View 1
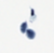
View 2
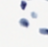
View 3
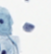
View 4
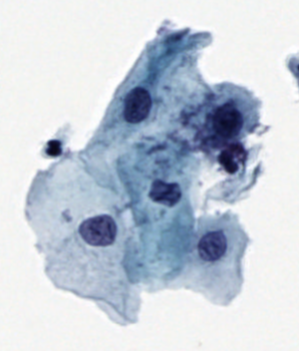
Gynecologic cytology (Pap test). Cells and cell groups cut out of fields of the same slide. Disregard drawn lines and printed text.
View 1: Trichomonas vaginalis
View 2: Trichomonas vaginalis
View 3: Trichomonas vaginalis
View 4: intermediate squamous cell(s)